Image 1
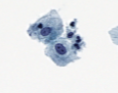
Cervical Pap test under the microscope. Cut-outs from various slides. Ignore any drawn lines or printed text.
Read as squamous metaplasia.
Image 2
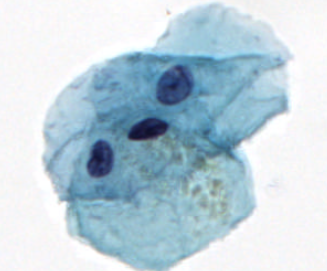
This shows intermediate squamous cell(s).
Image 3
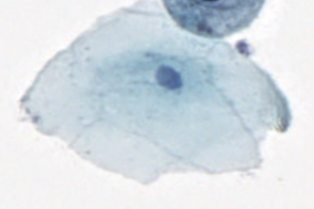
The finding here is superficial squamous cell(s).
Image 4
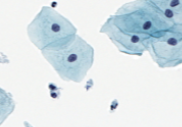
The finding here is intermediate squamous cell(s).
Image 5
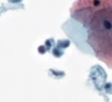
Seen here: Trichomonas vaginalis (category: organism).
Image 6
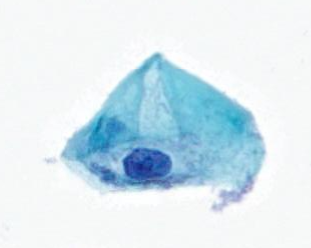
Interpretation: ASC-US.